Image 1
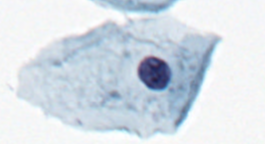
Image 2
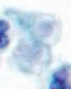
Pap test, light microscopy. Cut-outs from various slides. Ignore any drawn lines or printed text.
Image 1: intermediate squamous cell(s)
Image 2: Trichomonas vaginalis